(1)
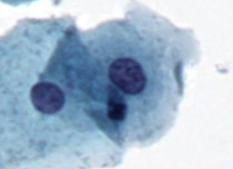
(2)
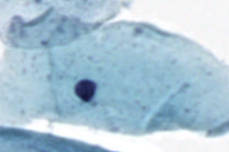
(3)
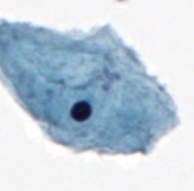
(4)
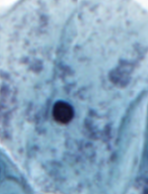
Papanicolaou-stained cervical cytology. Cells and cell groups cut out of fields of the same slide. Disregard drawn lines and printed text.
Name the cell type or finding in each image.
Image 1: intermediate squamous cell(s)
Image 2: superficial squamous cell(s)
Image 3: superficial squamous cell(s)
Image 4: superficial squamous cell(s)